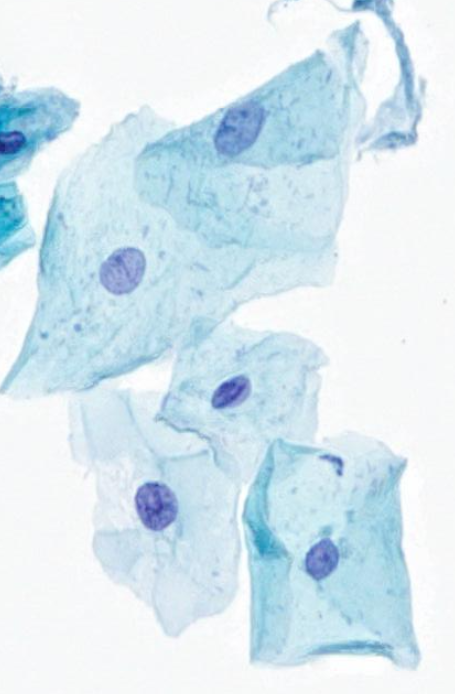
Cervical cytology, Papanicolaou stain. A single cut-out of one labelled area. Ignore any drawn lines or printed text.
Finding: intermediate squamous cell(s)
Category: normal cellular component